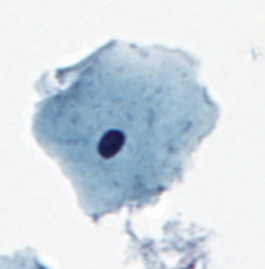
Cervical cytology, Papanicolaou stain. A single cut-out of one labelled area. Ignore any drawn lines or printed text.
Finding: intermediate squamous cell(s)
Category: normal cellular component